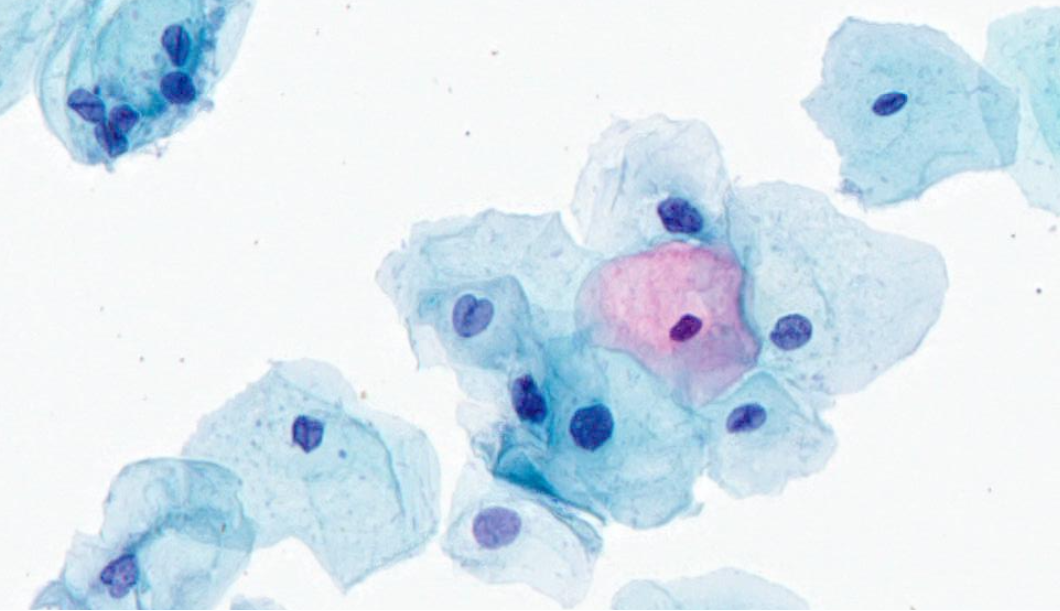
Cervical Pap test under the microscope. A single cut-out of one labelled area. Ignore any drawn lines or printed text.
The finding here is intermediate squamous cell(s).